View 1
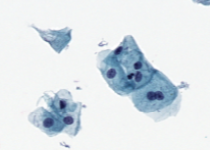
Papanicolaou-stained cervical cytology.
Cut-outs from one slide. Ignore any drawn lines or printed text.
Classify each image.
This shows intermediate squamous cell(s).
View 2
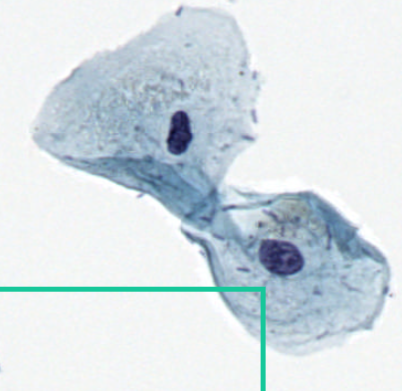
The finding here is intermediate squamous cell(s).
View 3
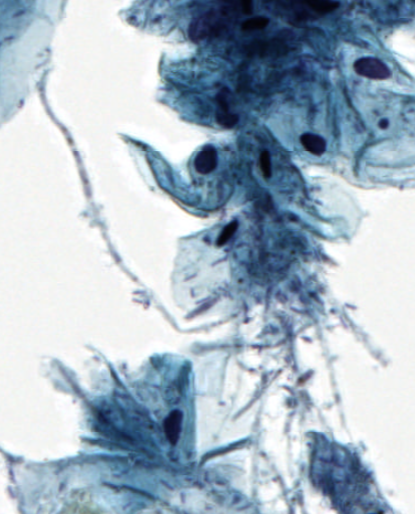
This shows fungal organisms morphologically consistent with Candida spp.
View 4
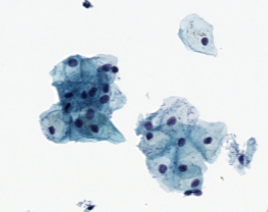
Read as intermediate squamous cell(s).
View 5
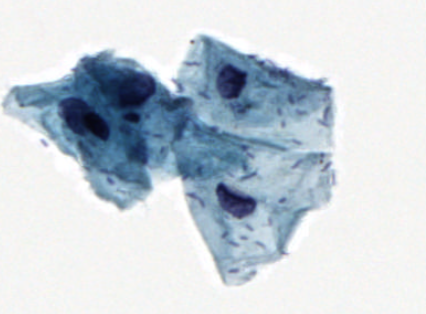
The finding here is intermediate squamous cell(s).
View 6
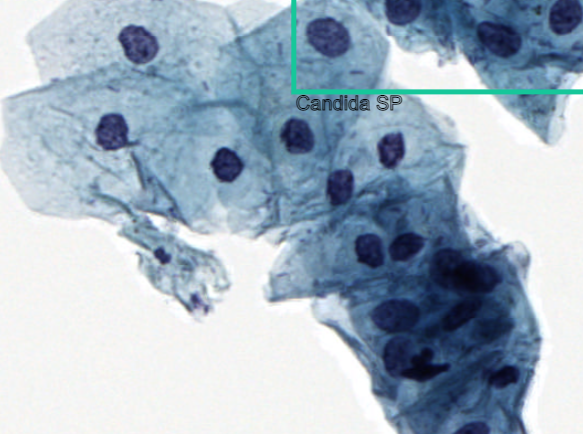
Read as intermediate squamous cell(s).
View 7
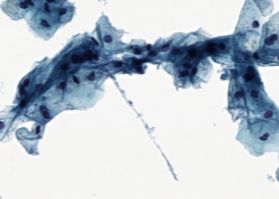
The finding here is fungal organisms morphologically consistent with Candida spp.
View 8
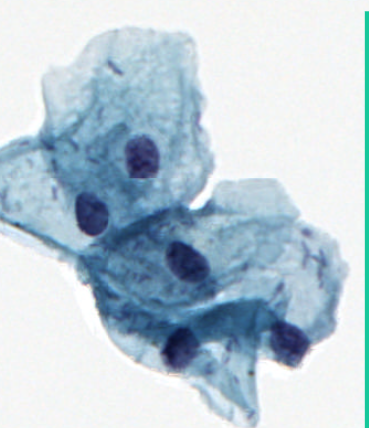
Intermediate squamous cell(s).